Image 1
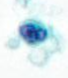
Gynecologic cytology (Pap test).
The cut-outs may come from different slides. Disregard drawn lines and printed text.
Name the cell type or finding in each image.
This shows polymorphonuclear neutrophil(s).
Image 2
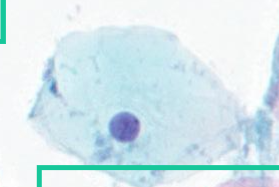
The finding here is intermediate squamous cell(s).
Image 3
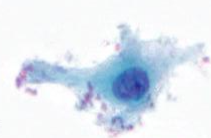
Read as squamous metaplasia.
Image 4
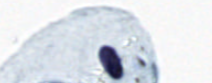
Intermediate squamous cell(s). Category: normal cellular component.
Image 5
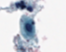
Parabasal cell(s). Category: normal cellular component.
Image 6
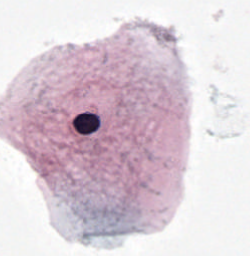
The finding here is superficial squamous cell(s).